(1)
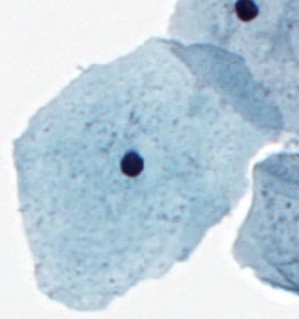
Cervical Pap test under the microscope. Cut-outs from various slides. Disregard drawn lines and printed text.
Finding: superficial squamous cell(s)
Category: normal cellular component
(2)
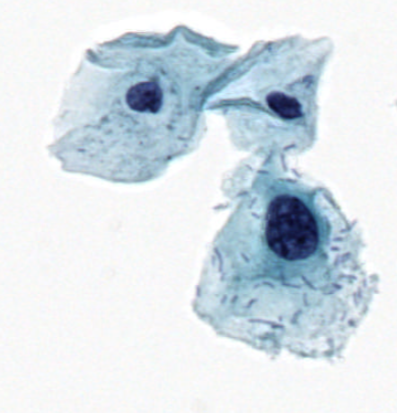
Finding: atypical squamous cells of undetermined significance (ASC-US)
Category: epithelial cell abnormality, squamous
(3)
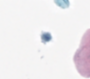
Finding: Trichomonas vaginalis
Category: organism
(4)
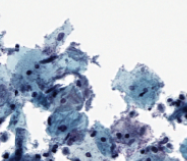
Finding: Gardnerella vaginalis
Category: organism
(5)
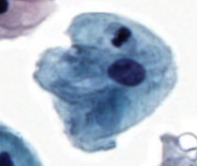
Finding: intermediate squamous cell(s)
Category: normal cellular component
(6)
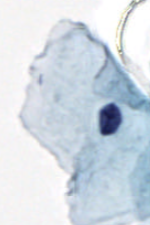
Finding: superficial squamous cell(s)
Category: normal cellular component
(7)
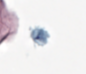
Finding: Trichomonas vaginalis
Category: organism
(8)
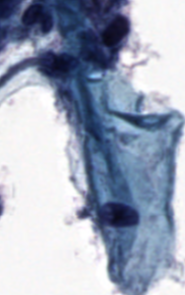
Finding: intermediate squamous cell(s)
Category: normal cellular component